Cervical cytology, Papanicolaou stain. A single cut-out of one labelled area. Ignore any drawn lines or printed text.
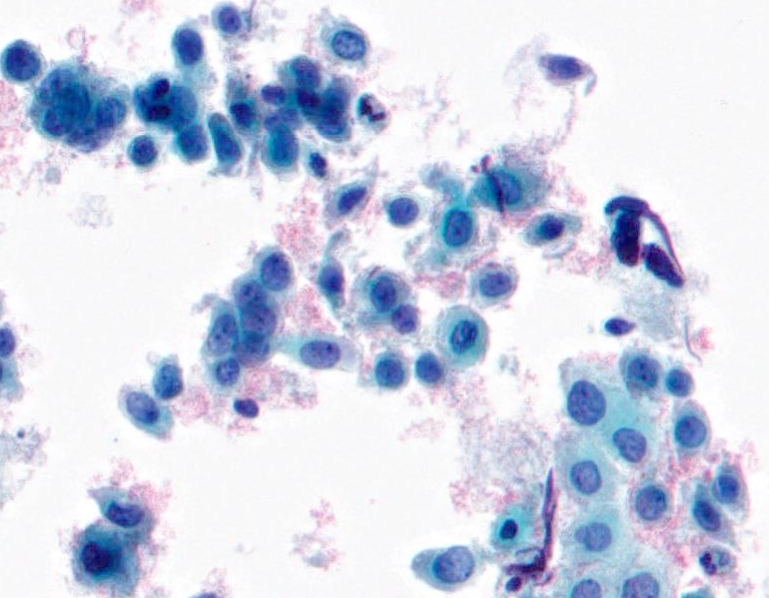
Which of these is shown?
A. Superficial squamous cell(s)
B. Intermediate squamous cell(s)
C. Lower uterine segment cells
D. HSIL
D. HSIL